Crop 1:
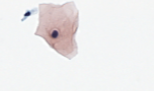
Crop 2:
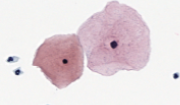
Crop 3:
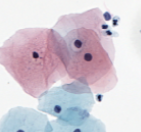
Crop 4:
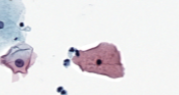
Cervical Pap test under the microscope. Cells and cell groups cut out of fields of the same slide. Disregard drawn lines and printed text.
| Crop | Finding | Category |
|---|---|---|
| 1 | superficial squamous cell(s) | normal cellular component |
| 2 | superficial squamous cell(s) | normal cellular component |
| 3 | superficial squamous cell(s) | normal cellular component |
| 4 | superficial squamous cell(s) | normal cellular component |